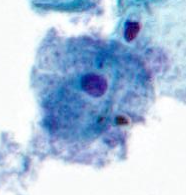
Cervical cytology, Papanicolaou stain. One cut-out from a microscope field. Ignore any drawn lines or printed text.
Finding: shift in flora suggestive of bacterial vaginosis
Category: organism